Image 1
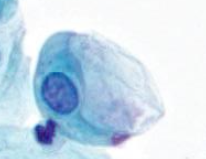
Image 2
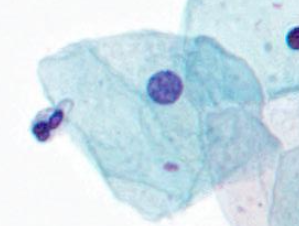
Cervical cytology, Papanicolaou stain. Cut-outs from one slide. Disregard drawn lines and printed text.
Image 1: LSIL
Image 2: intermediate squamous cell(s)